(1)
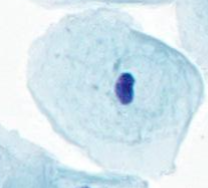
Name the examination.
Cervical cytology, Papanicolaou stain.
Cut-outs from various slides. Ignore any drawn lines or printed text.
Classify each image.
Superficial squamous cell(s).
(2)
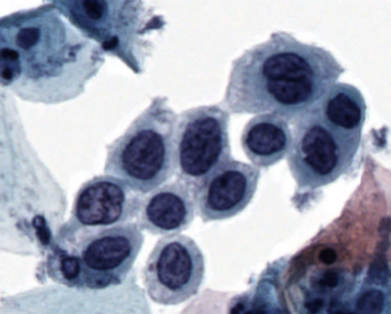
This shows atypical squamous cells, cannot exclude HSIL (ASC-H).
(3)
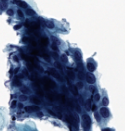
High-grade squamous intraepithelial lesion (HSIL).
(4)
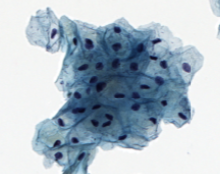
This shows intermediate squamous cell(s).
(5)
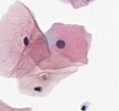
This shows superficial squamous cell(s).